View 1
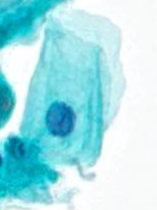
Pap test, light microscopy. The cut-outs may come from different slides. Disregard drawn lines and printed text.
Intermediate squamous cell(s). Category: normal cellular component.
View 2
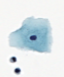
Superficial squamous cell(s). Category: normal cellular component.
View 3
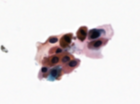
Seen here: low-grade squamous intraepithelial lesion (LSIL) (category: epithelial cell abnormality, squamous).
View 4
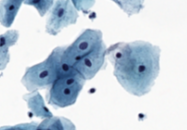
Intermediate squamous cell(s). Category: normal cellular component.
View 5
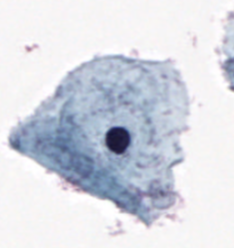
The finding here is superficial squamous cell(s).